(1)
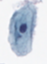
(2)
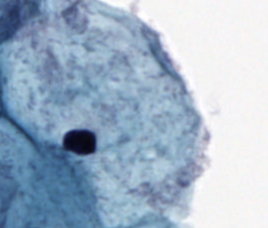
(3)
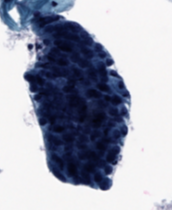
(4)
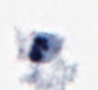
Papanicolaou-stained cervical cytology.
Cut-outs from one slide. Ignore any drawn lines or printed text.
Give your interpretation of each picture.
Image 1: intermediate squamous cell(s)
Image 2: superficial squamous cell(s)
Image 3: endocervical cell(s)
Image 4: polymorphonuclear neutrophil(s)